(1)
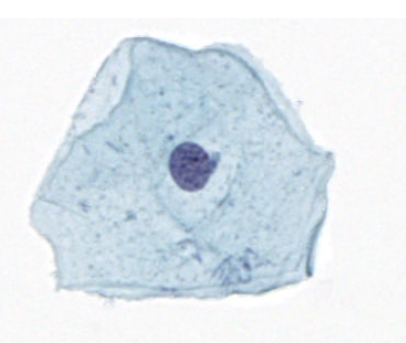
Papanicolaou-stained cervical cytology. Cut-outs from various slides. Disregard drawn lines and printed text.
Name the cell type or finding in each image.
Interpretation: intermediate squamous cell(s).
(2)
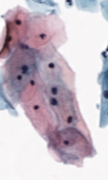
Read as superficial squamous cell(s).